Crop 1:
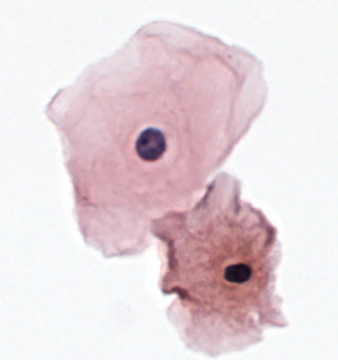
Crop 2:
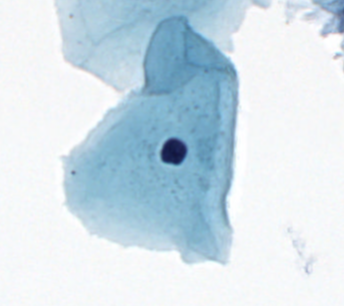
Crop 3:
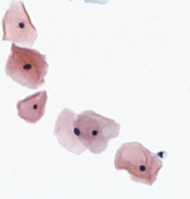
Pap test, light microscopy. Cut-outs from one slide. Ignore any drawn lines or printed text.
Crop 1: superficial squamous cell(s)
Crop 2: intermediate squamous cell(s)
Crop 3: superficial squamous cell(s)